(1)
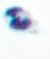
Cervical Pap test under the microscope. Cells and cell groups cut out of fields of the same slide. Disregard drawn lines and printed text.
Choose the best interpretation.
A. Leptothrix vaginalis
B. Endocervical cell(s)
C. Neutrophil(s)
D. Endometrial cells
C. Neutrophil(s)
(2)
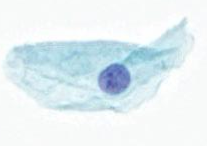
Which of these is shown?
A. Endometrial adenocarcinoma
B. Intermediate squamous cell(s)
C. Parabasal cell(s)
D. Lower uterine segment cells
B. Intermediate squamous cell(s)